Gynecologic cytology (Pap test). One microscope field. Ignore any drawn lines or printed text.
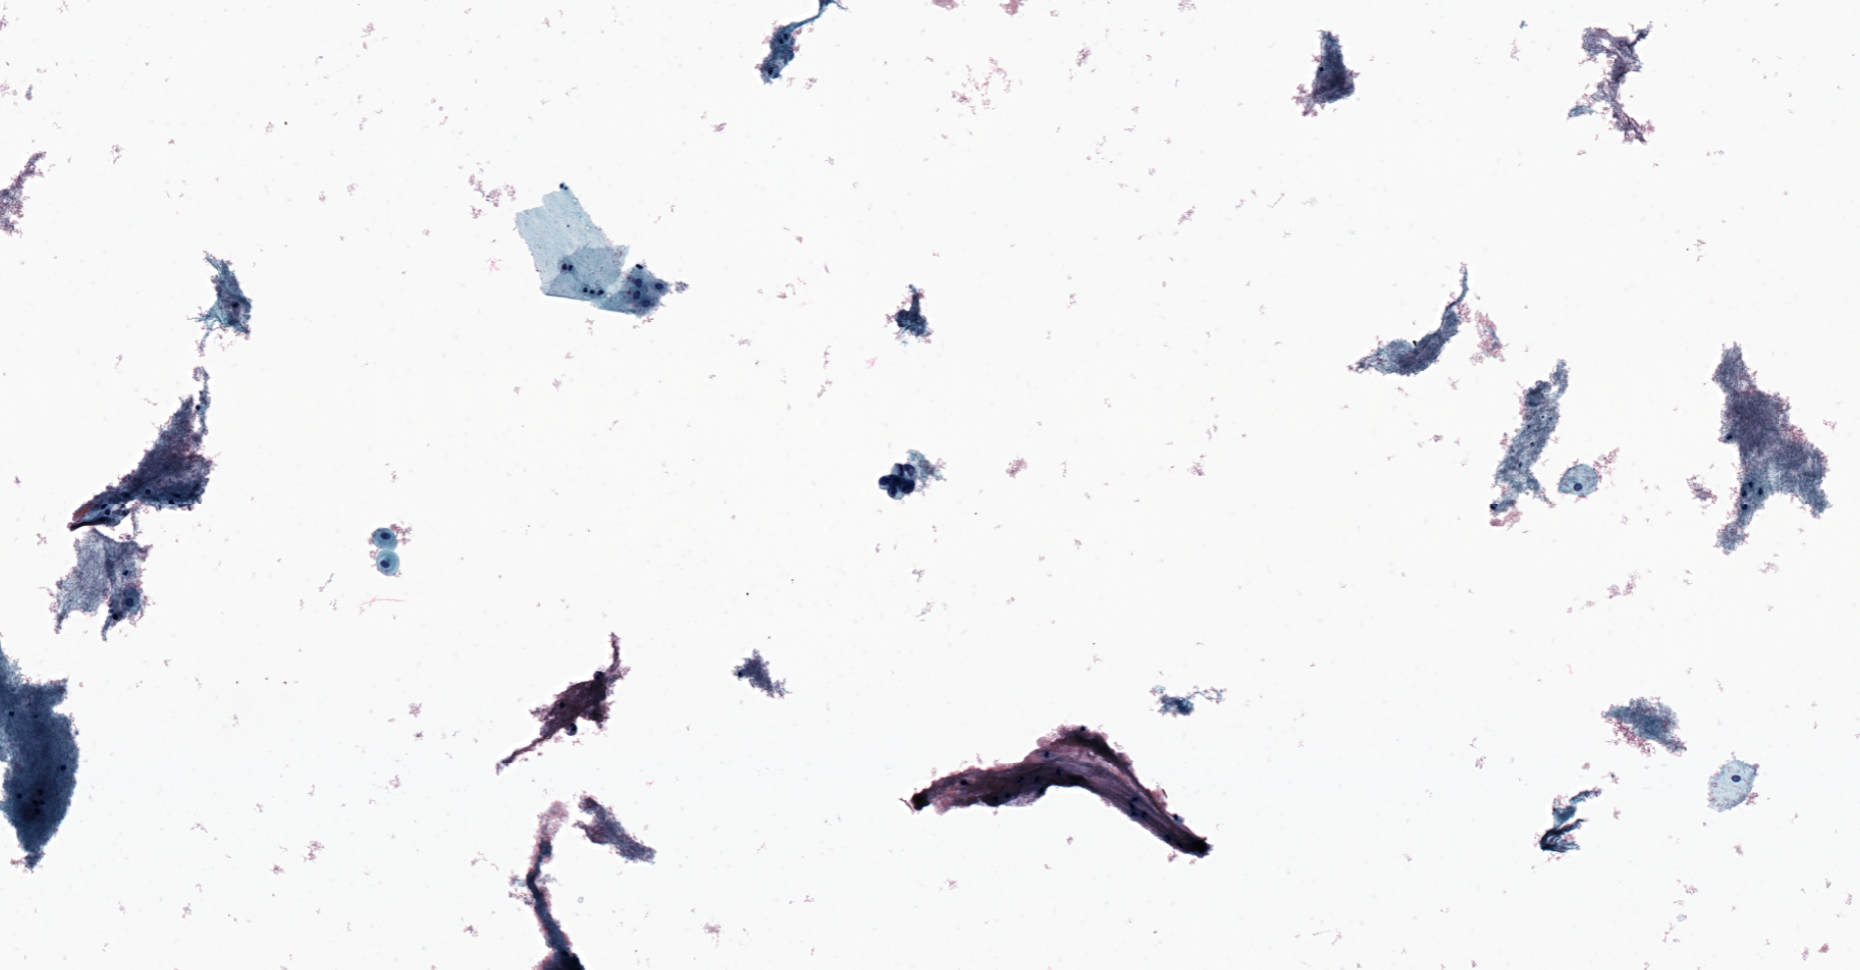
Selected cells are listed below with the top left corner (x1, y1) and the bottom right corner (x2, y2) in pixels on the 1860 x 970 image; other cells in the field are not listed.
- x1=605, y1=253, x2=691, y2=334: squamous metaplasia